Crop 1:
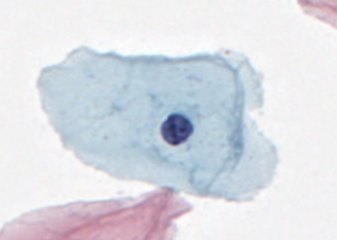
Gynecologic cytology (Pap test).
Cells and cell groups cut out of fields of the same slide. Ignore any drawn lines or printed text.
Finding: intermediate squamous cell(s)
Category: normal cellular component
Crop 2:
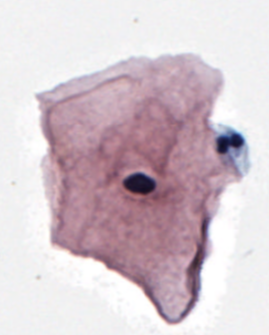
Finding: superficial squamous cell(s)
Category: normal cellular component
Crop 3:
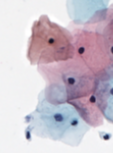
Finding: superficial squamous cell(s)
Category: normal cellular component